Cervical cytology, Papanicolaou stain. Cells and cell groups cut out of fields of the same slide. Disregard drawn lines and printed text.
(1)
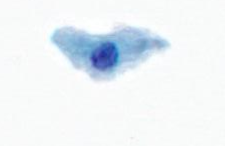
Read as squamous metaplasia.
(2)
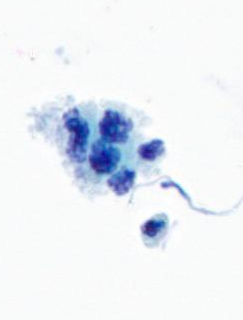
This shows polymorphonuclear neutrophil(s).
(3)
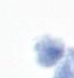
Read as Trichomonas vaginalis.
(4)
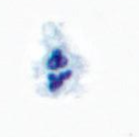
Polymorphonuclear neutrophil(s).